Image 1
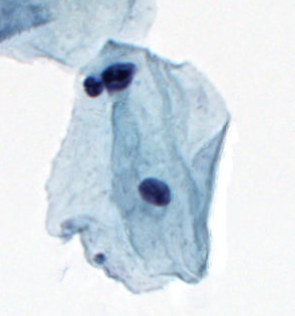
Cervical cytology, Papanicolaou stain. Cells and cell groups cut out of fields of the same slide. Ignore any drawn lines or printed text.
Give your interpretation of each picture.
Read as intermediate squamous cell(s).
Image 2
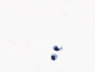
Interpretation: neutrophil(s).
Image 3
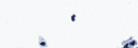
Neutrophil(s).
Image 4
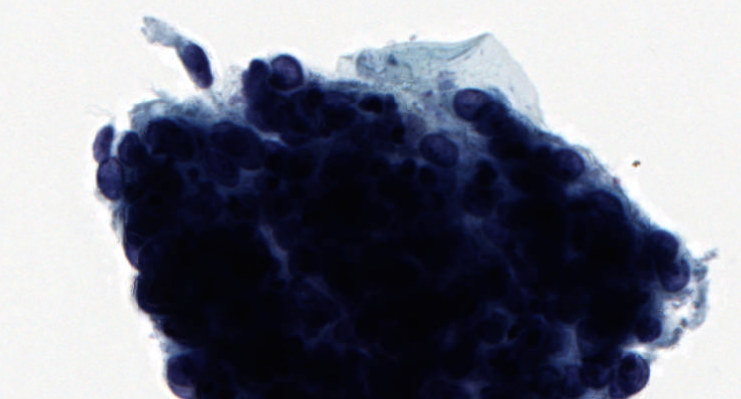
Seen here: ASC-H (category: epithelial cell abnormality, squamous).
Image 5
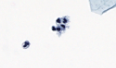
Neutrophil(s).
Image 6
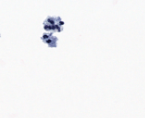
This shows neutrophil(s).
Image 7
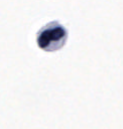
Read as neutrophil(s).
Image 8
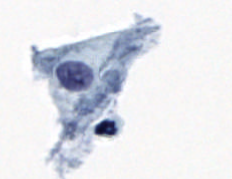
This shows intermediate squamous cell(s).